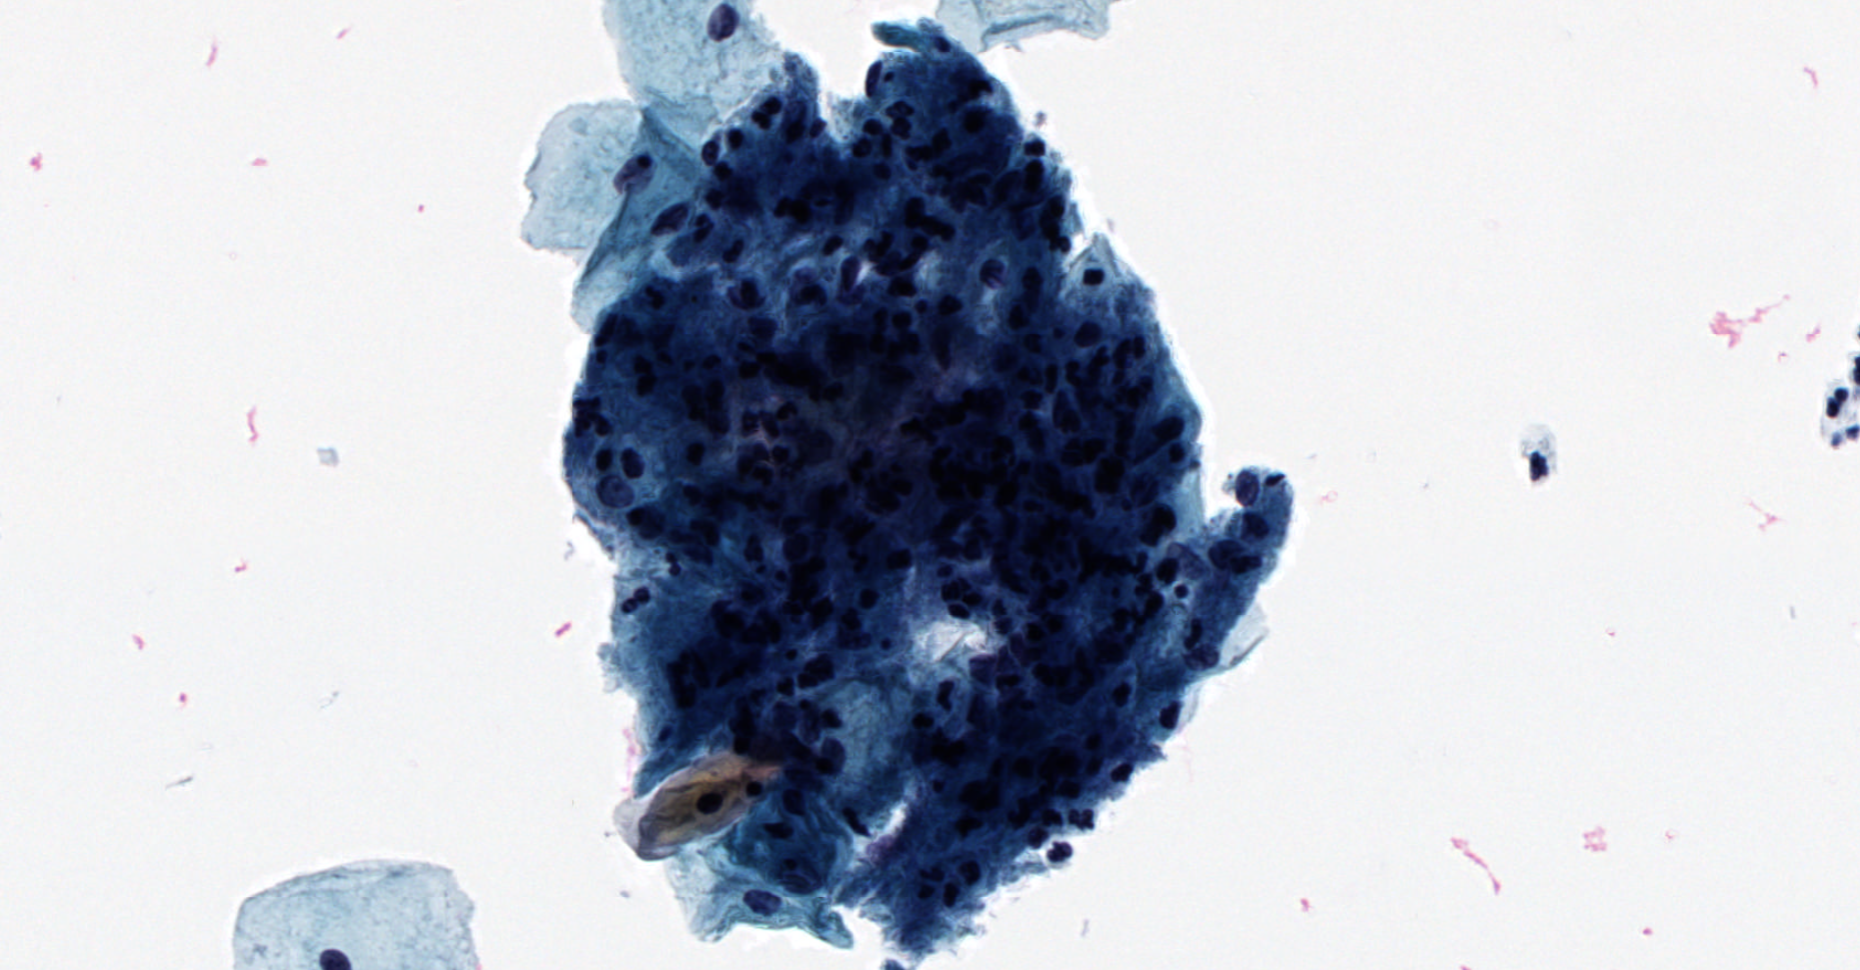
Papanicolaou-stained cervical cytology.
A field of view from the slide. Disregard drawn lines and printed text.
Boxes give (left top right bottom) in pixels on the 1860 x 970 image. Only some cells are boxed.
1. ASC-H: (474 49 1374 949)